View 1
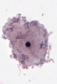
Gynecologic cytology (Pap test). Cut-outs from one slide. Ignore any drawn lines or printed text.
{"finding": "superficial squamous cell(s)", "category": "normal cellular component"}
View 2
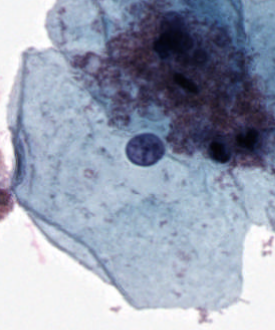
{"finding": "intermediate squamous cell(s)", "category": "normal cellular component"}
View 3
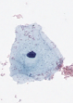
{"finding": "intermediate squamous cell(s)", "category": "normal cellular component"}
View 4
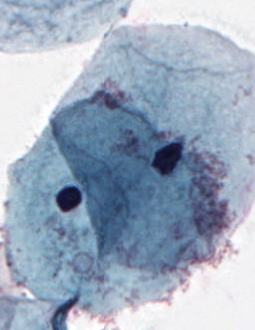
{"finding": "intermediate squamous cell(s)", "category": "normal cellular component"}